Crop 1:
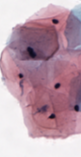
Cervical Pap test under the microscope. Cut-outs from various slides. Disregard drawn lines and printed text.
Seen here: superficial squamous cell(s) (category: normal cellular component).
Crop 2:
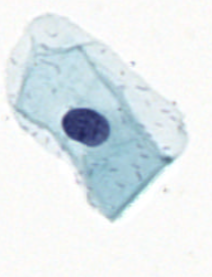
Read as intermediate squamous cell(s).
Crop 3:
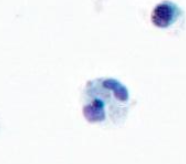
This shows neutrophil(s).
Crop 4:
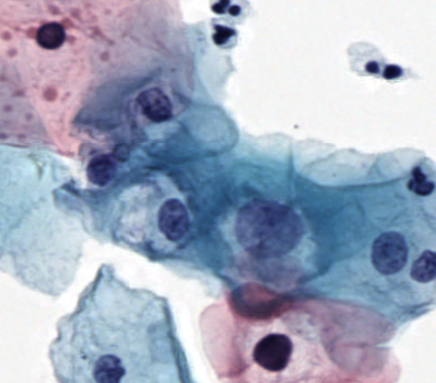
The finding here is LSIL.